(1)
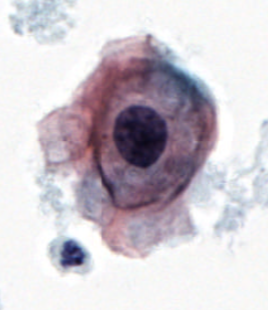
Gynecologic cytology (Pap test).
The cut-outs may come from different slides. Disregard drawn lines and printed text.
Finding: LSIL
Category: epithelial cell abnormality, squamous
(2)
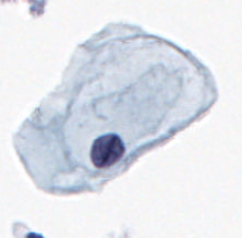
Finding: intermediate squamous cell(s)
Category: normal cellular component
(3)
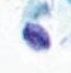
Finding: lymphocyte(s)
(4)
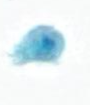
Finding: Trichomonas vaginalis
Category: organism
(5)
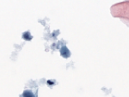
Finding: Trichomonas vaginalis
Category: organism